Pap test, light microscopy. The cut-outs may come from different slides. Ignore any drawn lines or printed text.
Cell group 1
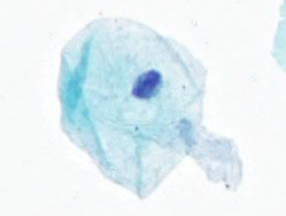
Read as intermediate squamous cell(s).
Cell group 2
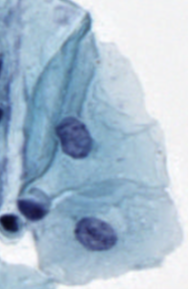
Read as intermediate squamous cell(s).
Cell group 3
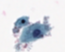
Interpretation: parabasal cell(s).
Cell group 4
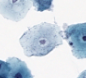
Squamous cell(s) with a perinuclear halo.